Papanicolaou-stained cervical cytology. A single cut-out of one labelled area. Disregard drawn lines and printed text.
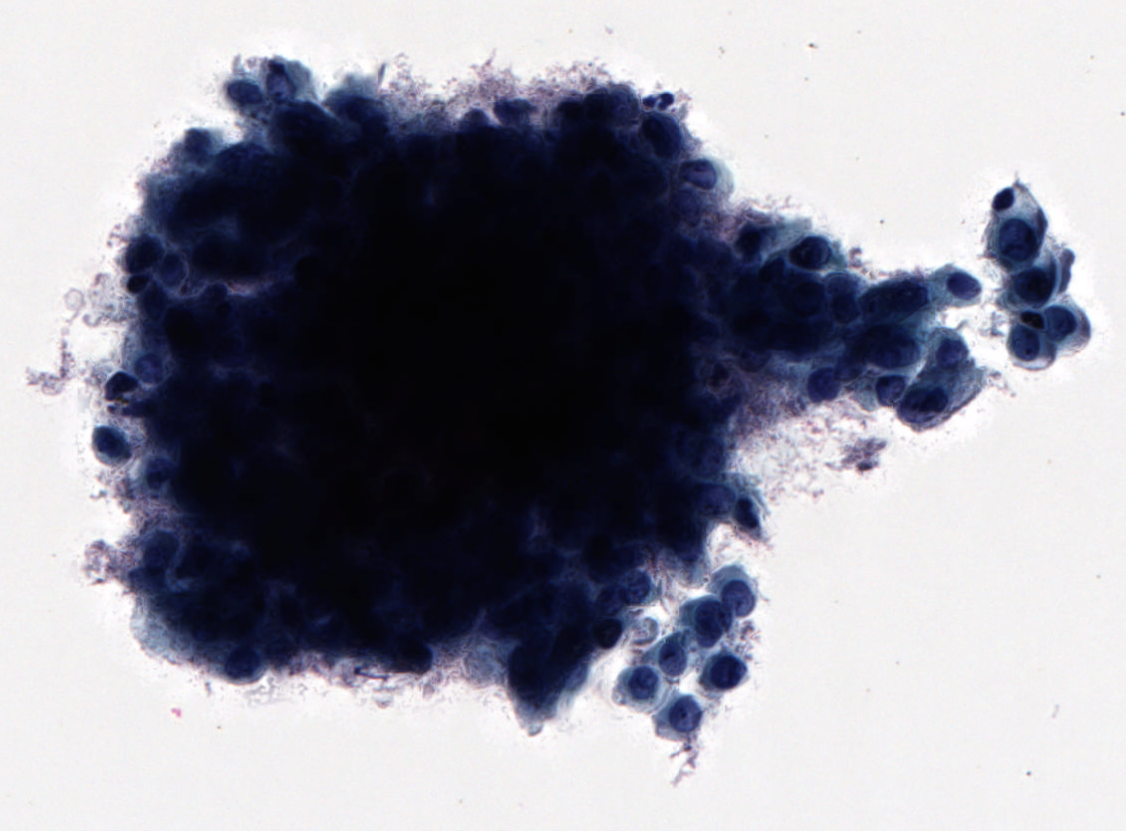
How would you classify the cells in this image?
This shows atypical squamous cells, cannot exclude HSIL (ASC-H).